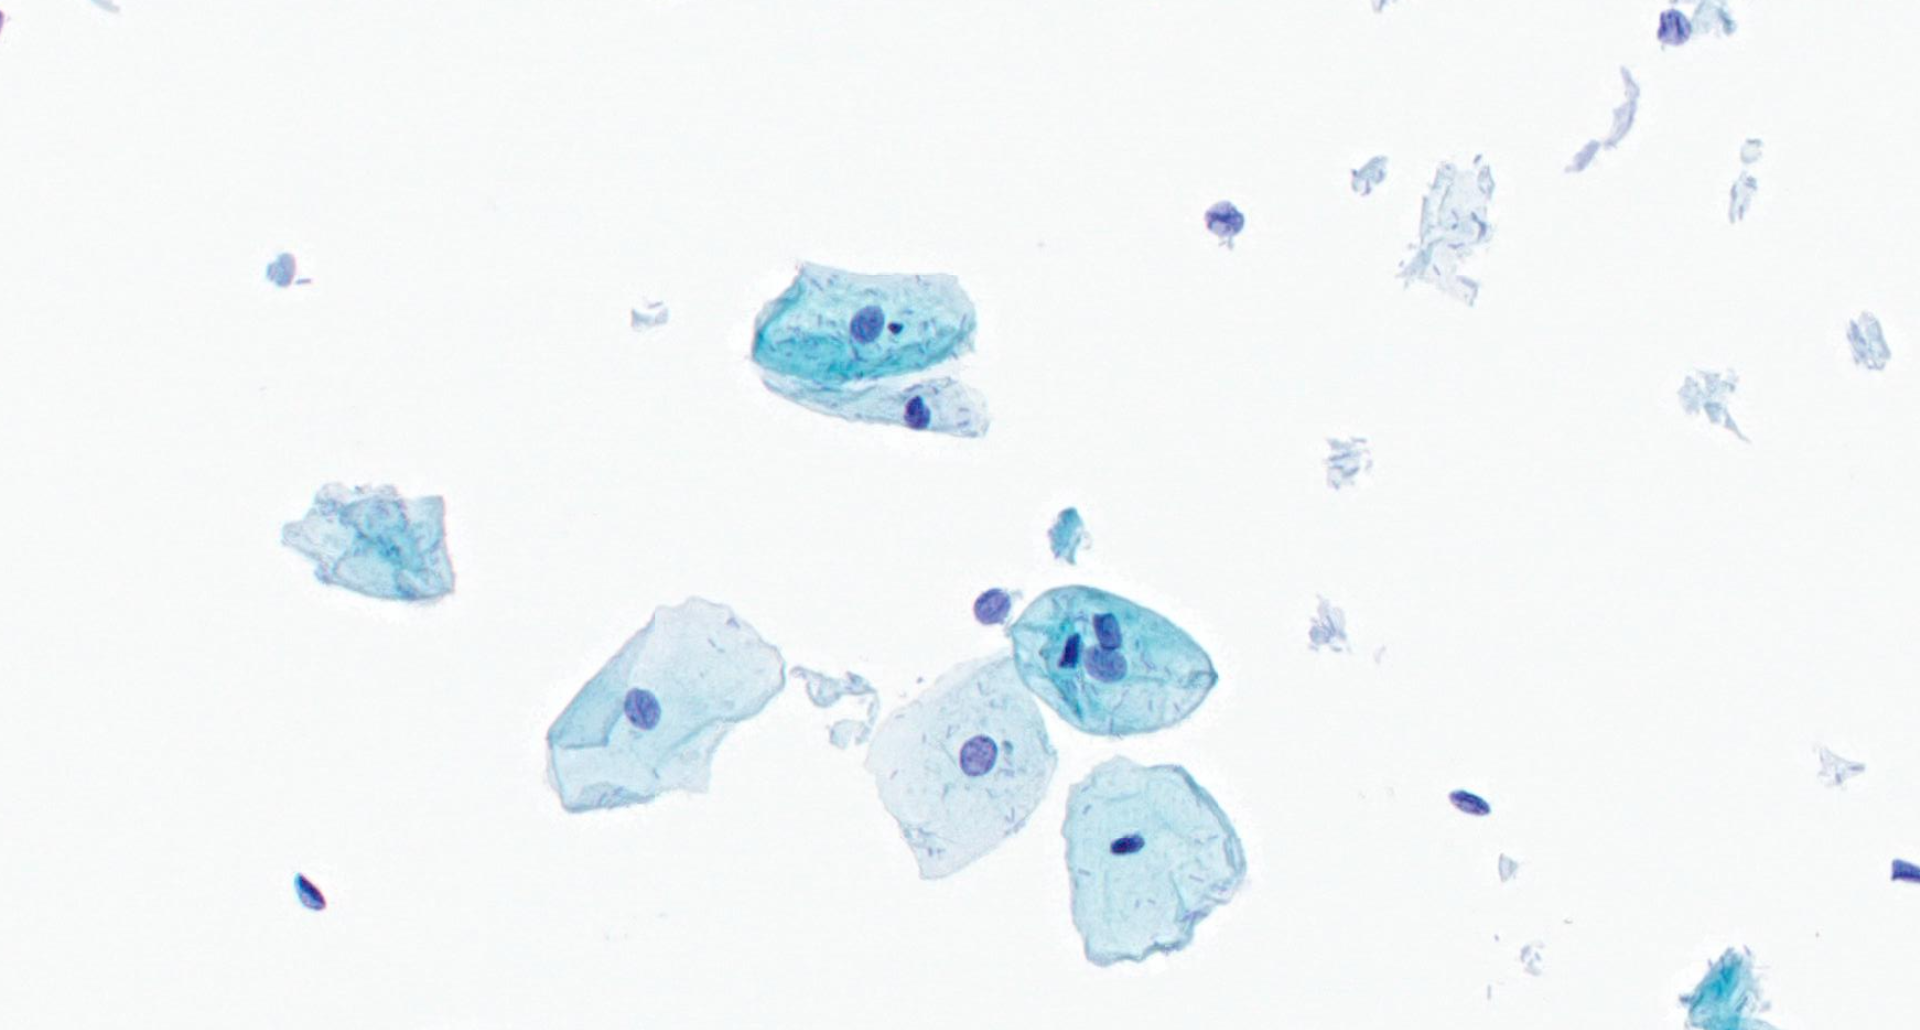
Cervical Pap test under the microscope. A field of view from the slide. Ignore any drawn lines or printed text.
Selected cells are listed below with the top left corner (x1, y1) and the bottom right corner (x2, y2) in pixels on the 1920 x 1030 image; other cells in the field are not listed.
1. Intermediate squamous cell(s): x1=506, y1=588, x2=844, y2=837
2. Intermediate squamous cell(s): x1=735, y1=230, x2=1021, y2=478
3. Intermediate squamous cell(s): x1=852, y1=626, x2=1065, y2=902
4. Lymphocyte(s): x1=941, y1=562, x2=1050, y2=637
5. Superficial squamous cell(s): x1=1026, y1=744, x2=1272, y2=1010
6. Lymphocyte(s): x1=1185, y1=175, x2=1269, y2=261
7. Lymphocyte(s): x1=1634, y1=0, x2=1726, y2=74